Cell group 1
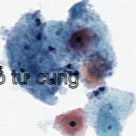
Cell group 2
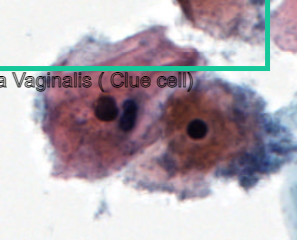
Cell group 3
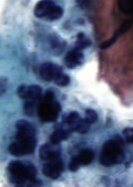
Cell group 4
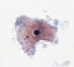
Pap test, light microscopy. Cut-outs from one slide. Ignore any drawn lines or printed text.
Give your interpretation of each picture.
Cell group 1: Gardnerella vaginalis (shift in flora suggestive of bacterial vaginosis)
Cell group 2: Gardnerella vaginalis (shift in flora suggestive of bacterial vaginosis)
Cell group 3: polymorphonuclear neutrophil(s)
Cell group 4: Gardnerella vaginalis (shift in flora suggestive of bacterial vaginosis)